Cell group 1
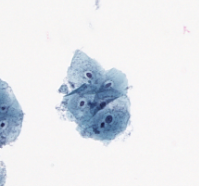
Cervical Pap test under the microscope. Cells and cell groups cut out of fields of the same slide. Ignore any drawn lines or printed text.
Interpretation: squamous cell(s) with a perinuclear halo.
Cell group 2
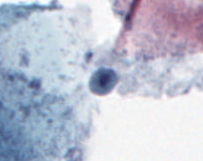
Read as Trichomonas vaginalis.
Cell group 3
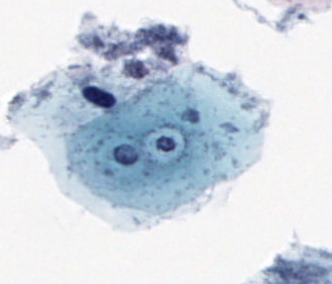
Read as squamous cell(s) with a perinuclear halo.
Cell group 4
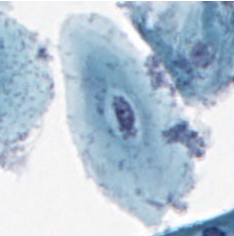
Interpretation: squamous cell(s) with a perinuclear halo.
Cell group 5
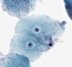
The finding here is squamous cell(s) with a perinuclear halo.
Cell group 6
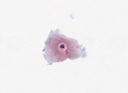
Read as squamous cell(s) with a perinuclear halo.